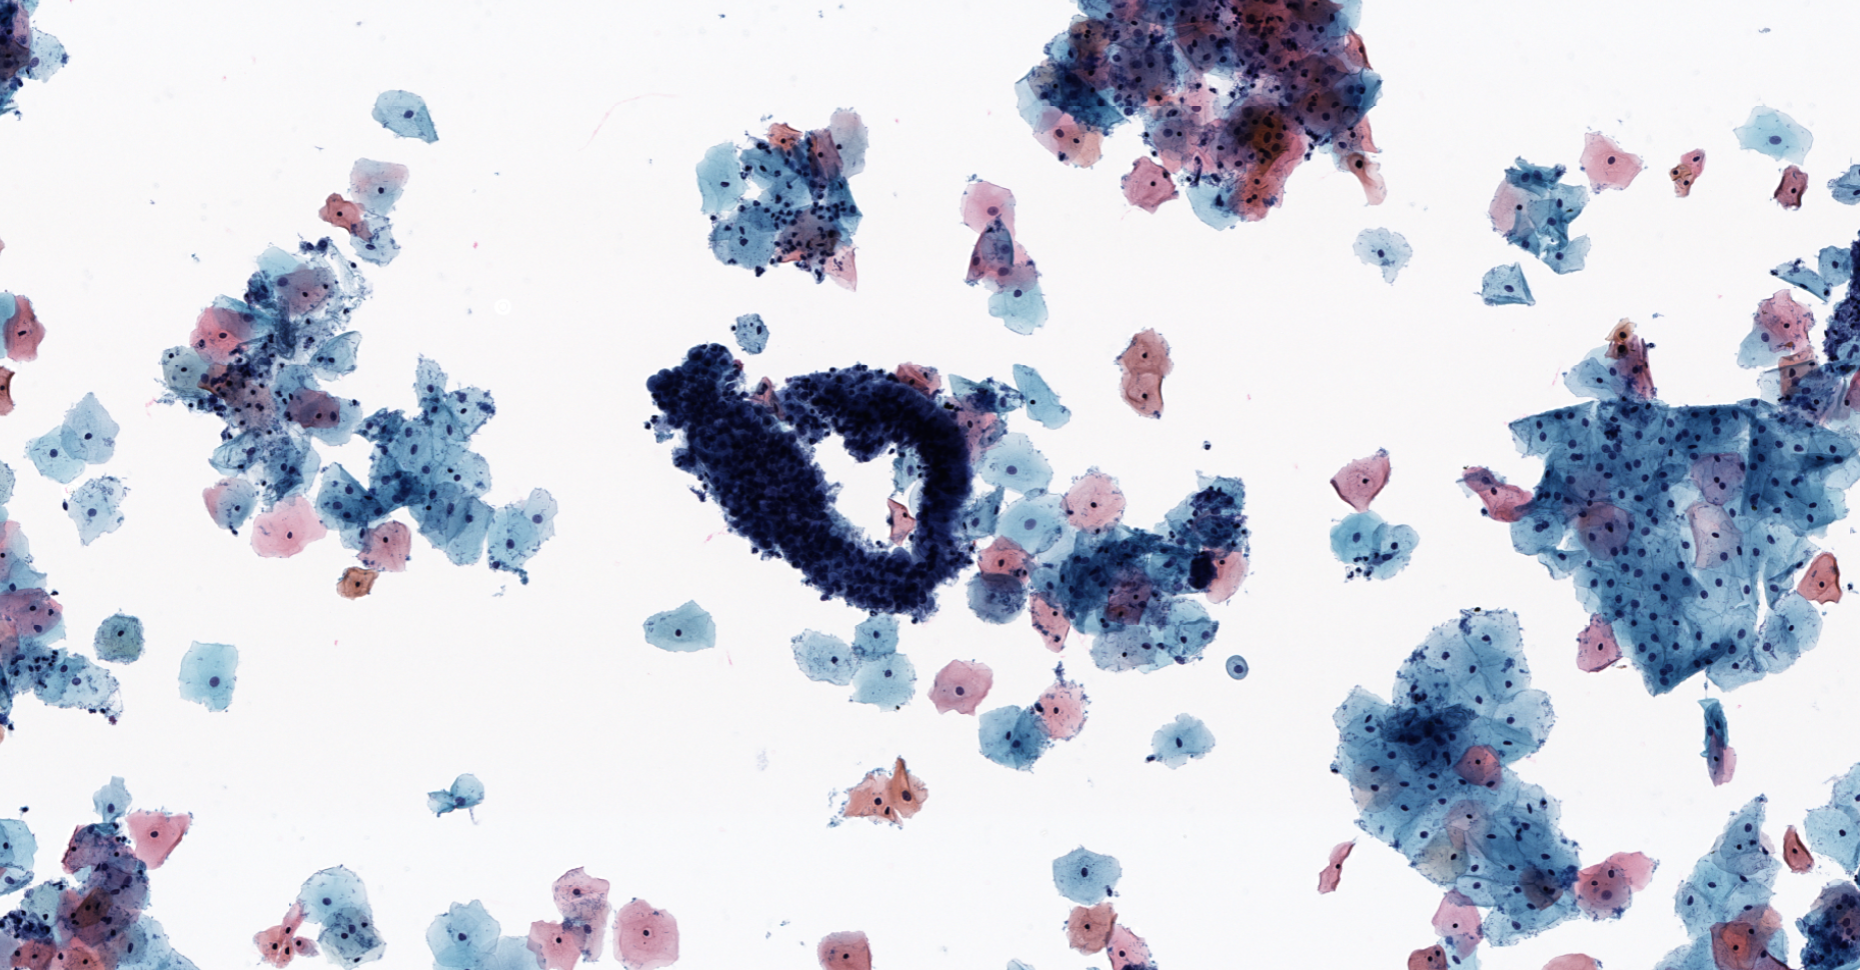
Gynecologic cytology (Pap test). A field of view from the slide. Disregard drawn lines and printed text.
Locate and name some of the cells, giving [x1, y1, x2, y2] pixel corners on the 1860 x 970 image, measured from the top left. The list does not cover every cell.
Endocervical cell(s) at [627, 324, 1005, 659]